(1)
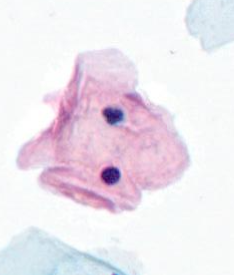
Pap test, light microscopy.
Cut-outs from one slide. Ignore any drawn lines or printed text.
This shows superficial squamous cell(s).
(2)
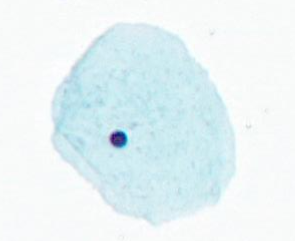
This shows superficial squamous cell(s).
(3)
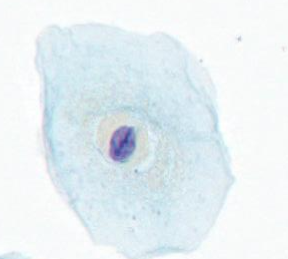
The finding here is intermediate squamous cell(s).
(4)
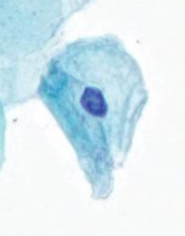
The finding here is intermediate squamous cell(s).
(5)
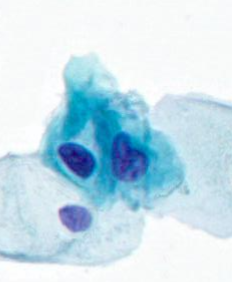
The finding here is ASC-US.
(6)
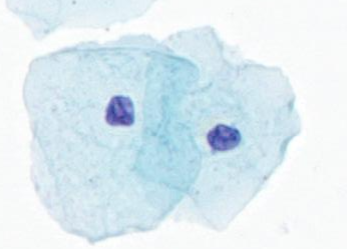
Read as intermediate squamous cell(s).